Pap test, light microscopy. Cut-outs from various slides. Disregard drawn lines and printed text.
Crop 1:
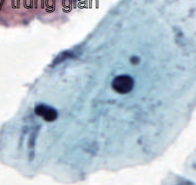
Interpretation: superficial squamous cell(s).
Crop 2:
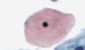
This shows superficial squamous cell(s).
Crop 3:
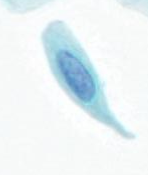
Squamous metaplasia. Category: non-neoplastic finding.
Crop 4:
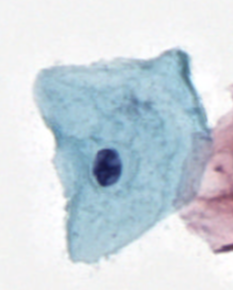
Seen here: intermediate squamous cell(s) (category: normal cellular component).
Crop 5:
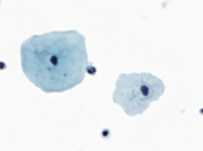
Superficial squamous cell(s).
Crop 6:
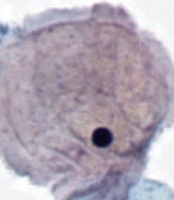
The finding here is superficial squamous cell(s).
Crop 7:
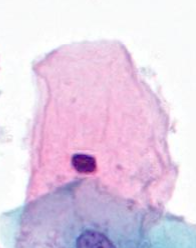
Superficial squamous cell(s). Category: normal cellular component.
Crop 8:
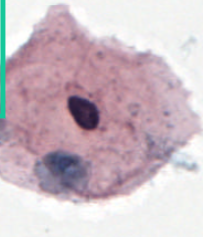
This shows superficial squamous cell(s).